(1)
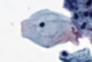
Cervical Pap test under the microscope.
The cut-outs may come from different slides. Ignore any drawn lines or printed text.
Superficial squamous cell(s).
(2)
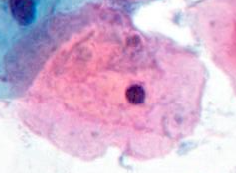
Superficial squamous cell(s). Category: normal cellular component.
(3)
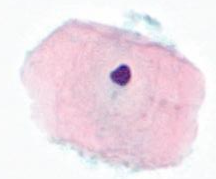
The finding here is superficial squamous cell(s).
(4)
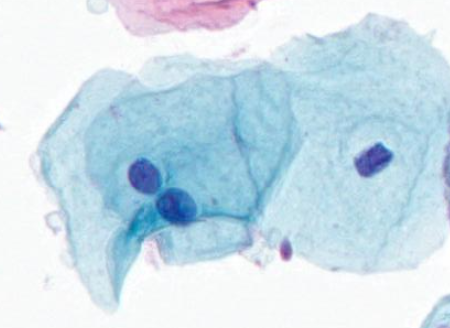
Intermediate squamous cell(s). Category: normal cellular component.
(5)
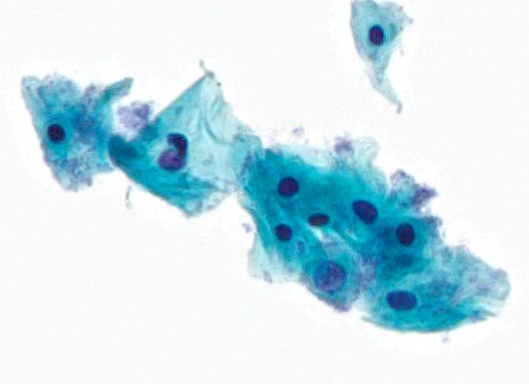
Intermediate squamous cell(s). Category: normal cellular component.
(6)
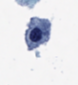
Interpretation: low-grade squamous intraepithelial lesion (LSIL).
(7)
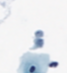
Read as Trichomonas vaginalis.
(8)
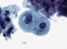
Read as parabasal cell(s).